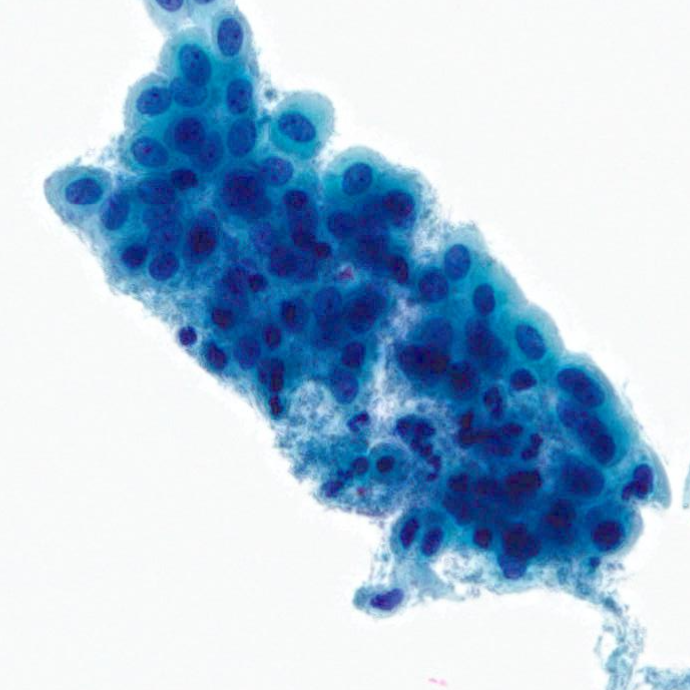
Gynecologic cytology (Pap test).
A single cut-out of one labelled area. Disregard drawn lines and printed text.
Interpretation: squamous metaplasia.